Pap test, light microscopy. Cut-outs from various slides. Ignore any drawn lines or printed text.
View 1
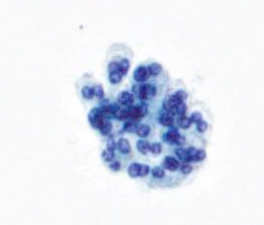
{"finding": "neutrophil(s)"}
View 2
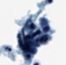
{"finding": "endocervical cell(s)", "category": "normal cellular component"}
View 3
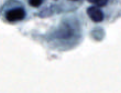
{"finding": "Trichomonas vaginalis", "category": "organism"}
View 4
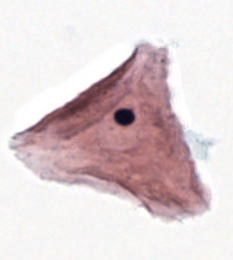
{"finding": "superficial squamous cell(s)", "category": "normal cellular component"}